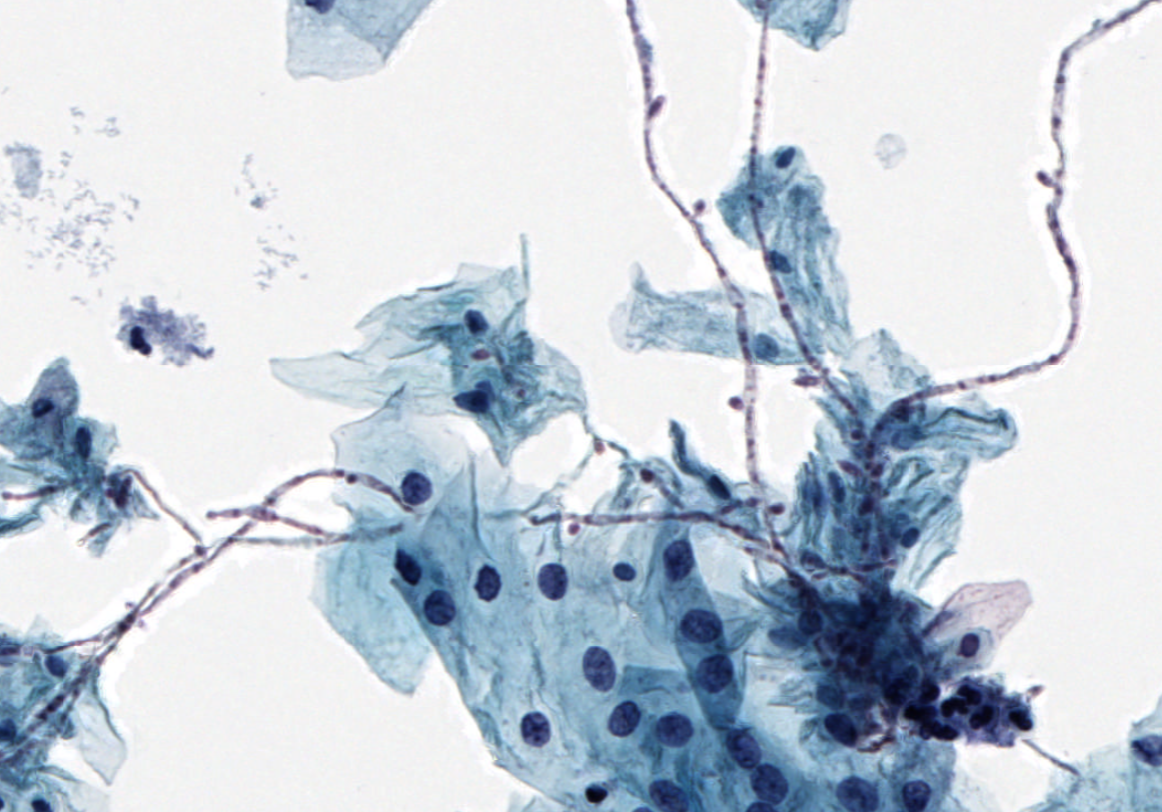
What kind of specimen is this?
Gynecologic cytology (Pap test).
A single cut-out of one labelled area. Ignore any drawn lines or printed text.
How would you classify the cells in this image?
Candida spp. Category: organism.